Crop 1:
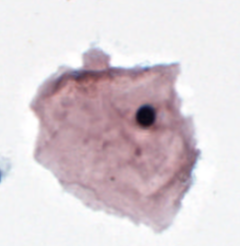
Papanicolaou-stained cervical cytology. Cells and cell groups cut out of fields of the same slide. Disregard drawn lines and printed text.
Superficial squamous cell(s).
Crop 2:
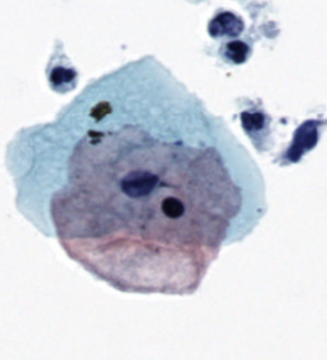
This shows superficial squamous cell(s).
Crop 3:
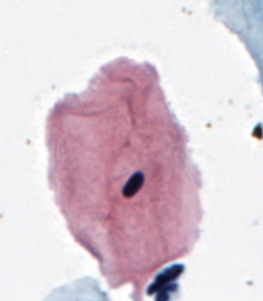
Read as superficial squamous cell(s).
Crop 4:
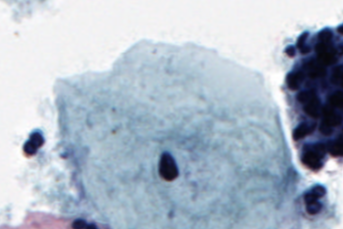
This shows superficial squamous cell(s).
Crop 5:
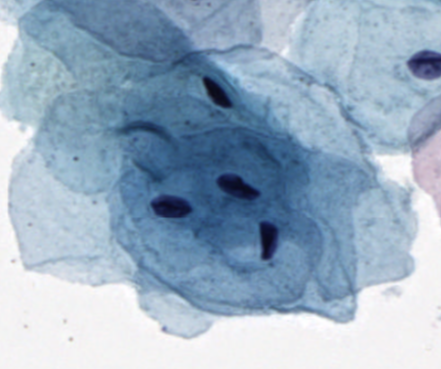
This shows superficial squamous cell(s).
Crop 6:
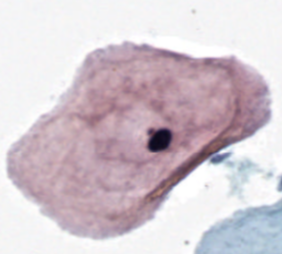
Interpretation: superficial squamous cell(s).